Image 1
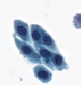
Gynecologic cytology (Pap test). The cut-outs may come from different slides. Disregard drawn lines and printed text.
Squamous metaplasia.
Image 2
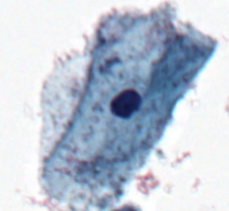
Intermediate squamous cell(s). Category: normal cellular component.
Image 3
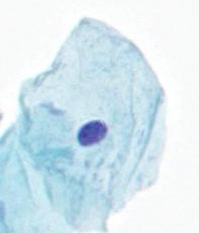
Seen here: intermediate squamous cell(s) (category: normal cellular component).
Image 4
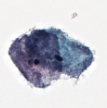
Seen here: Gardnerella vaginalis (shift in flora suggestive of bacterial vaginosis) (category: organism).
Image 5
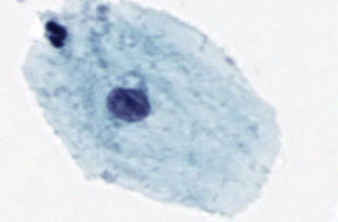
Seen here: intermediate squamous cell(s) (category: normal cellular component).
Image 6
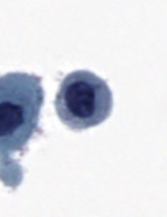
Squamous metaplasia. Category: non-neoplastic finding.